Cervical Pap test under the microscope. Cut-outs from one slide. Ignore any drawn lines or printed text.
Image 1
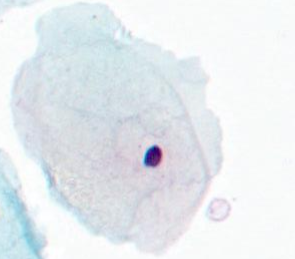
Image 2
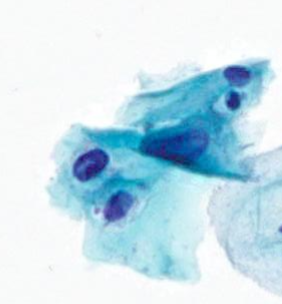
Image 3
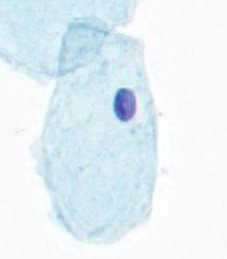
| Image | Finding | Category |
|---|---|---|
| 1 | superficial squamous cell(s) | normal cellular component |
| 2 | ASC-US | epithelial cell abnormality, squamous |
| 3 | intermediate squamous cell(s) | normal cellular component |